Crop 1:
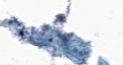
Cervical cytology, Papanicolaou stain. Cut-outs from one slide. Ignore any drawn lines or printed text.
The finding here is Gardnerella vaginalis (shift in flora suggestive of bacterial vaginosis).
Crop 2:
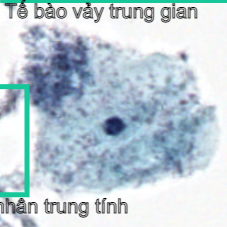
Gardnerella vaginalis (shift in flora suggestive of bacterial vaginosis). Category: organism.
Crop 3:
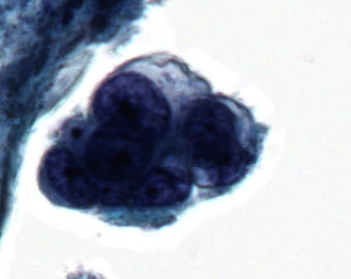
This shows atypical glandular cells, favor neoplastic (AGC-FN).
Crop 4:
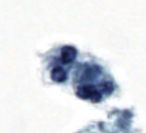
This shows neutrophil(s).
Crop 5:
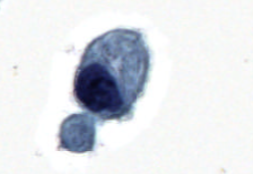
Atypical endocervical cells, NOS. Category: epithelial cell abnormality, glandular.